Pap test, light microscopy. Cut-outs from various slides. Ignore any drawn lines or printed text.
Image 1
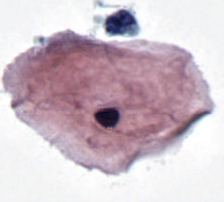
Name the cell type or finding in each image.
The finding here is superficial squamous cell(s).
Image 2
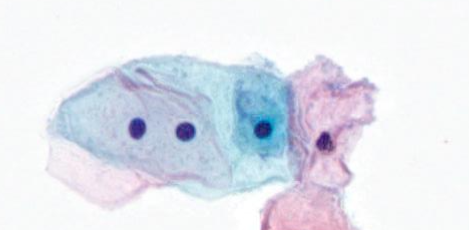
This shows superficial squamous cell(s).
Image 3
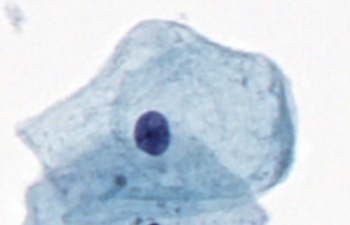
The finding here is intermediate squamous cell(s).
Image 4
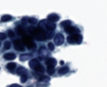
ASC-H. Category: epithelial cell abnormality, squamous.
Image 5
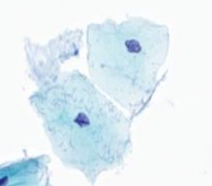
Read as intermediate squamous cell(s).